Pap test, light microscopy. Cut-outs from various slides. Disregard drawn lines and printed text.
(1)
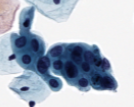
{"finding": "squamous metaplasia", "category": "non-neoplastic finding"}
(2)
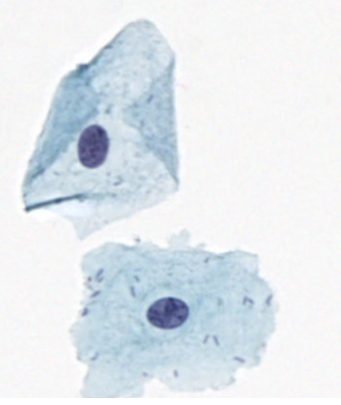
{"finding": "intermediate squamous cell(s)", "category": "normal cellular component"}
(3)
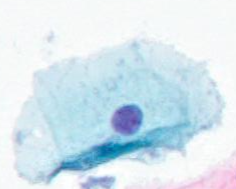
{"finding": "intermediate squamous cell(s)", "category": "normal cellular component"}
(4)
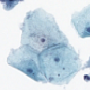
{"finding": "superficial squamous cell(s)", "category": "normal cellular component"}
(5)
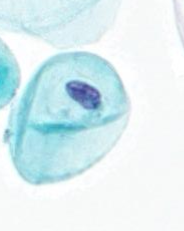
{"finding": "parabasal cell(s)", "category": "normal cellular component"}